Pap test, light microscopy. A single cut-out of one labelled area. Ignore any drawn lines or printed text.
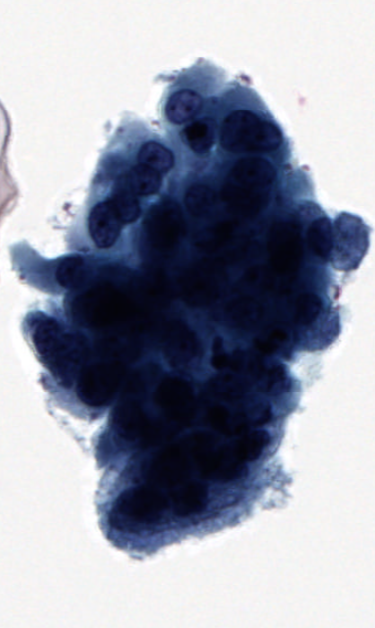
HSIL. Category: epithelial cell abnormality, squamous.